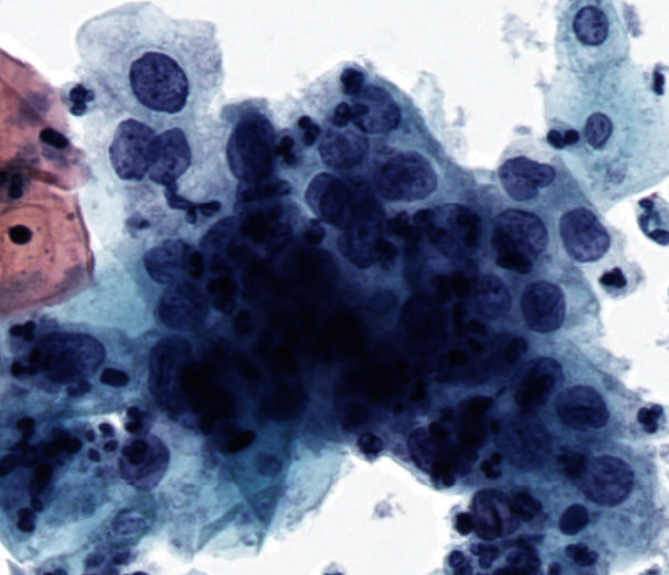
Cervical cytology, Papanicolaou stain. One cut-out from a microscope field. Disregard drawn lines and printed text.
{"finding": "ASC-H", "category": "epithelial cell abnormality, squamous"}